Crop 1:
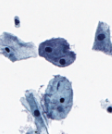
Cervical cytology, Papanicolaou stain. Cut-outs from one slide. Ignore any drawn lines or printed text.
Interpretation: shift in flora suggestive of bacterial vaginosis.
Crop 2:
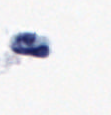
Polymorphonuclear neutrophil(s).
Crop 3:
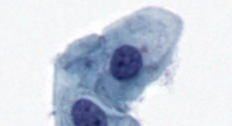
The finding here is parabasal cell(s).
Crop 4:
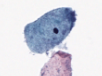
Shift in flora suggestive of bacterial vaginosis. Category: organism.
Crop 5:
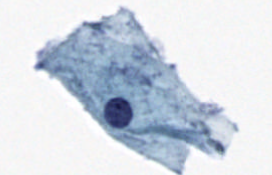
This shows intermediate squamous cell(s).